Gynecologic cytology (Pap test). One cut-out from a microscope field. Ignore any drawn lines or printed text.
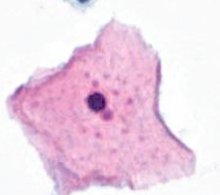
Superficial squamous cell(s).